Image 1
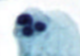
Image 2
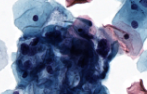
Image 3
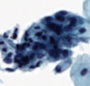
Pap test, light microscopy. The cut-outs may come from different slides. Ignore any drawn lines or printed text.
Image 1: polymorphonuclear neutrophil(s)
Image 2: low-grade squamous intraepithelial lesion (LSIL)
Image 3: endocervical glandular cell(s)